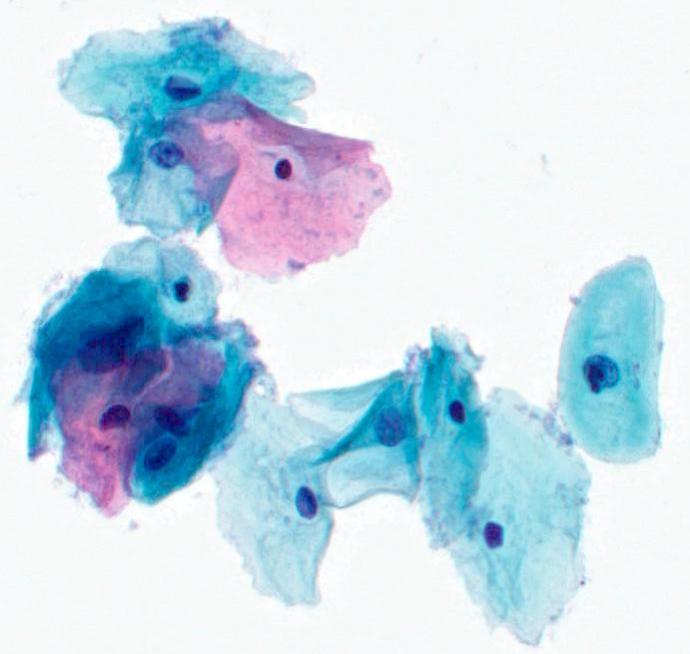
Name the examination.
Cervical Pap test under the microscope.
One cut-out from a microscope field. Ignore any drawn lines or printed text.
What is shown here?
Read as intermediate squamous cell(s).